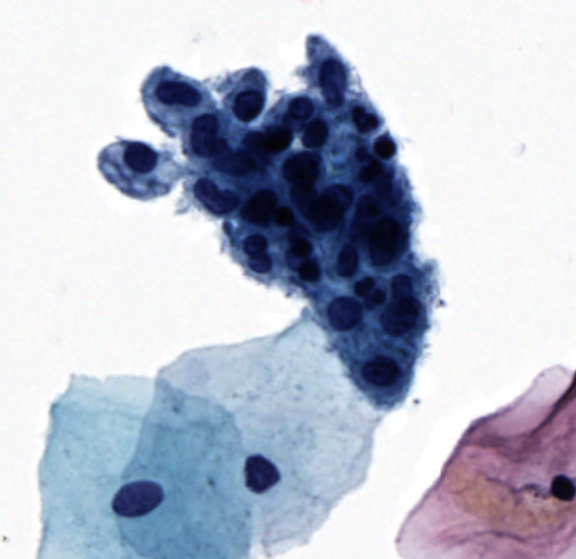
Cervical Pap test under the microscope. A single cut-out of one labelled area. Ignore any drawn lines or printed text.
Interpretation: squamous metaplasia.